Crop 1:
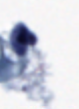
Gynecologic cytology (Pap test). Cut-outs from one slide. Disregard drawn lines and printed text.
The finding here is neutrophil(s).
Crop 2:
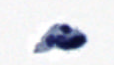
Interpretation: neutrophil(s).
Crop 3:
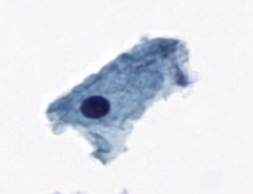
Interpretation: intermediate squamous cell(s).
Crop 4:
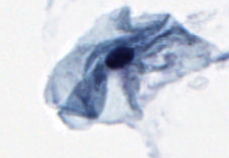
This shows intermediate squamous cell(s).
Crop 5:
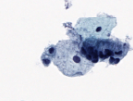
Gardnerella vaginalis (shift in flora suggestive of bacterial vaginosis). Category: organism.